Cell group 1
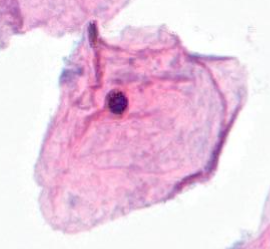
Papanicolaou-stained cervical cytology.
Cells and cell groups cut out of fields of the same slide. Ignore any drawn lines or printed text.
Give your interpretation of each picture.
Read as superficial squamous cell(s).
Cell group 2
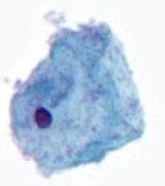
Interpretation: Gardnerella vaginalis (shift in flora suggestive of bacterial vaginosis).
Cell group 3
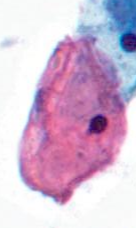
Superficial squamous cell(s). Category: normal cellular component.
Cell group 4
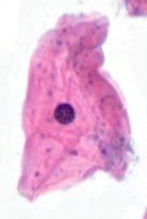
Interpretation: superficial squamous cell(s).